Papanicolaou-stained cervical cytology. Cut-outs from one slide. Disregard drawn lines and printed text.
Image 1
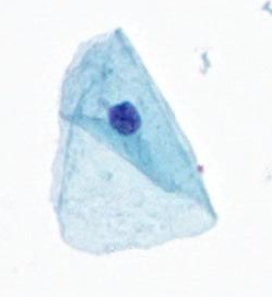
The finding here is intermediate squamous cell(s).
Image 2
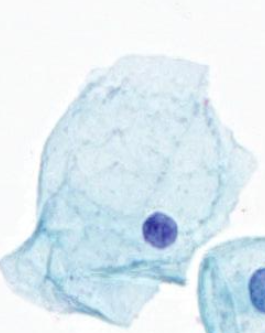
Interpretation: intermediate squamous cell(s).
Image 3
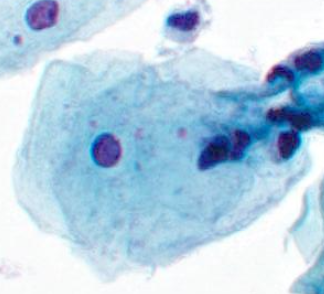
This shows superficial squamous cell(s).
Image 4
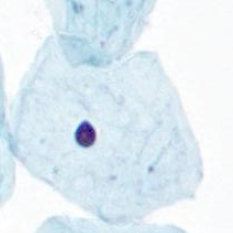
The finding here is superficial squamous cell(s).